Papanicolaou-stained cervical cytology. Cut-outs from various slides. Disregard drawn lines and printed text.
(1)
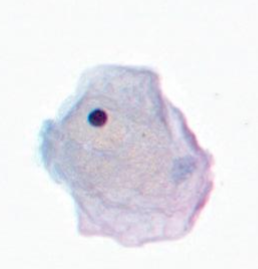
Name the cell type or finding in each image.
Seen here: superficial squamous cell(s) (category: normal cellular component).
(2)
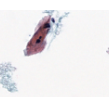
Interpretation: superficial squamous cell(s).
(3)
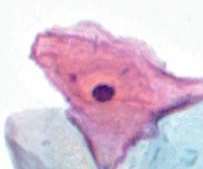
The finding here is superficial squamous cell(s).
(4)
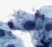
Intermediate squamous cell(s).
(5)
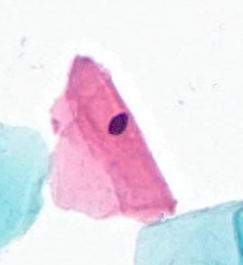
This shows superficial squamous cell(s).